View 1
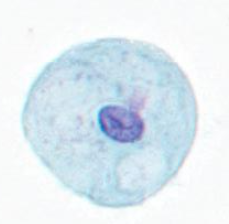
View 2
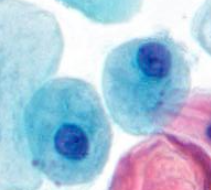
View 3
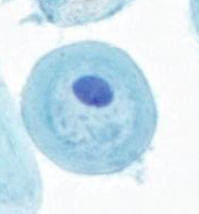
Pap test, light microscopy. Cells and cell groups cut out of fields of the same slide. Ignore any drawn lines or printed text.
View 1: intermediate squamous cell(s)
View 2: parabasal cell(s)
View 3: parabasal cell(s)